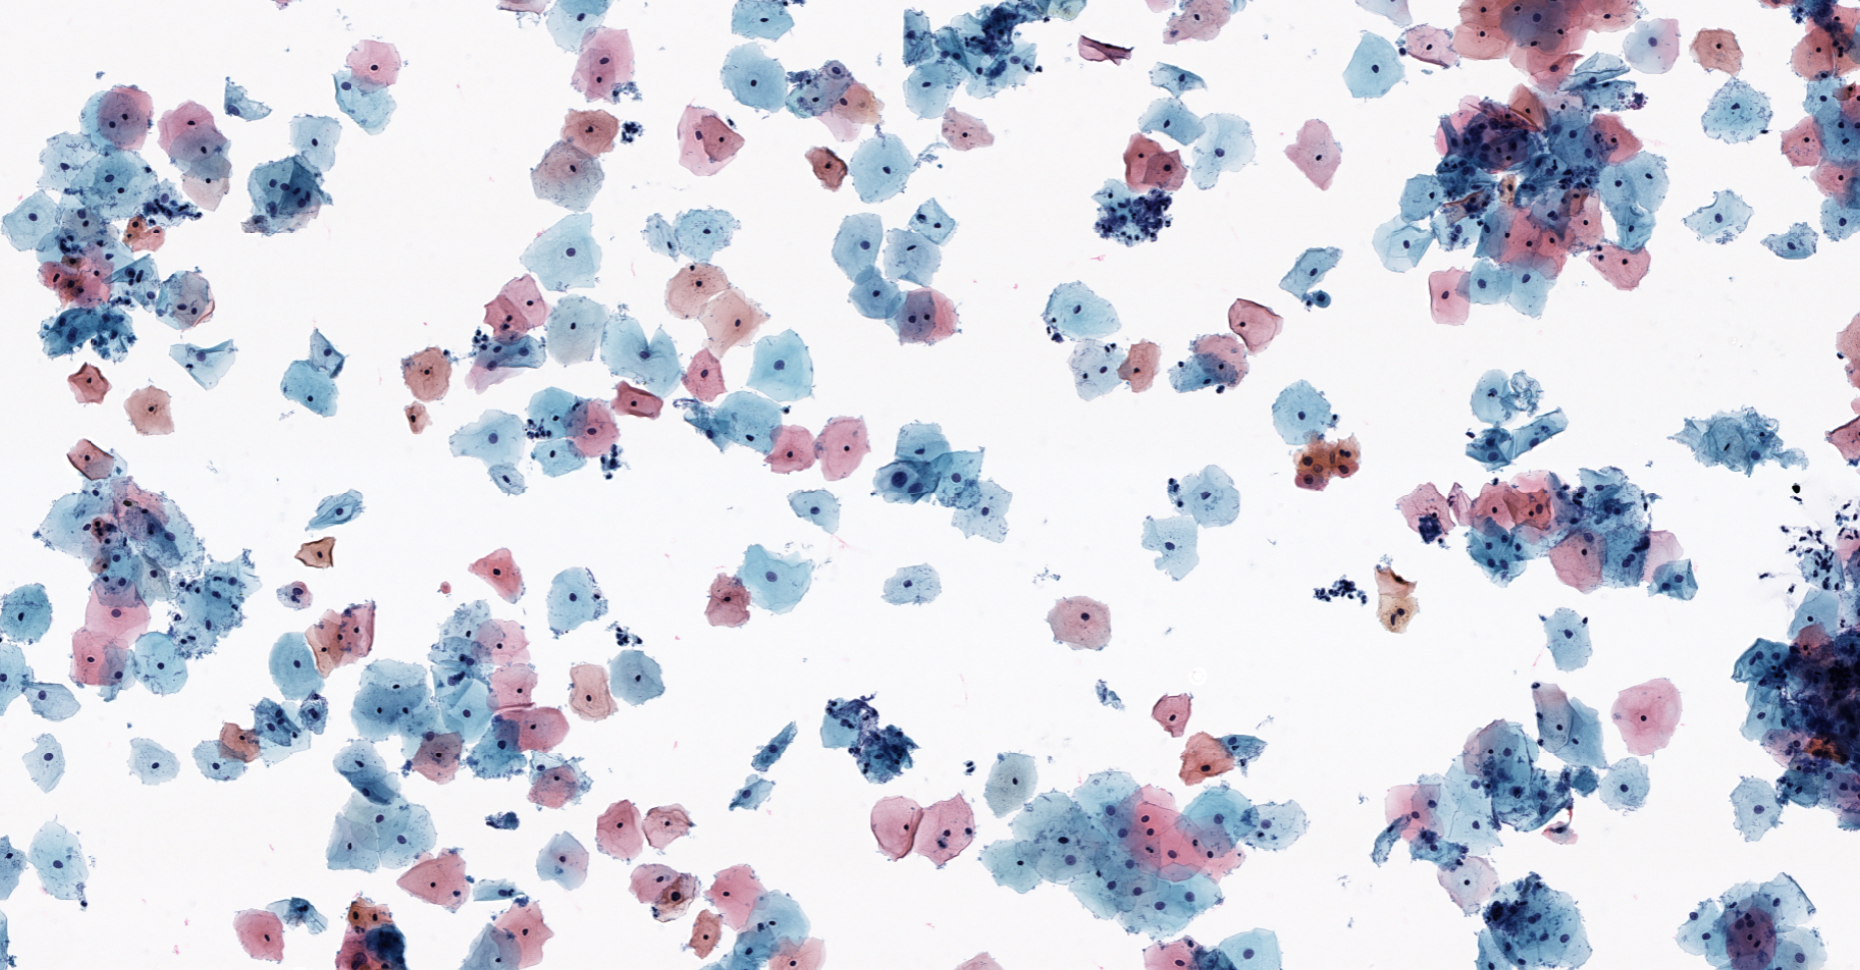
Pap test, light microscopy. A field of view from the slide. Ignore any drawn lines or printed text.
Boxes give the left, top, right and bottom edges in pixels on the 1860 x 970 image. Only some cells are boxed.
Atypical squamous cells of undetermined significance (ASC-US) at left=854, top=434, right=996, bottom=541